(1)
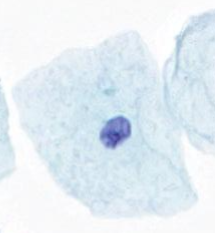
Cervical cytology, Papanicolaou stain.
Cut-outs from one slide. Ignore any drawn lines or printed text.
Interpretation: intermediate squamous cell(s).
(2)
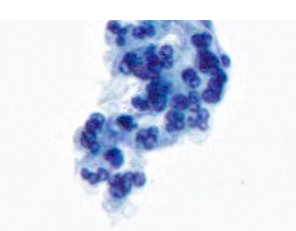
Polymorphonuclear neutrophil(s).
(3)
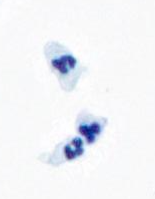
Read as polymorphonuclear neutrophil(s).
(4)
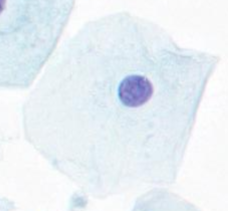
This shows intermediate squamous cell(s).
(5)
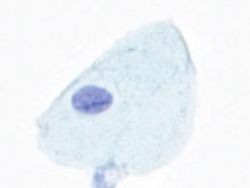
Intermediate squamous cell(s).